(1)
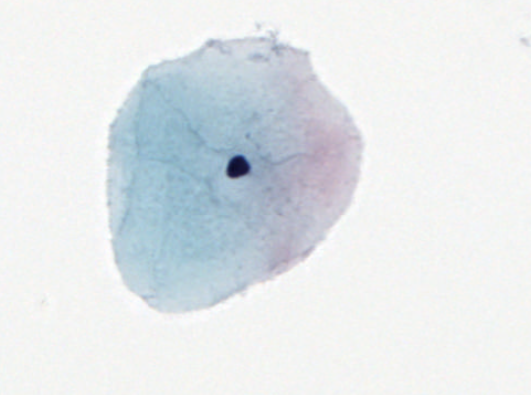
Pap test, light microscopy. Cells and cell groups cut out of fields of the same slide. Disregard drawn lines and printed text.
Read as superficial squamous cell(s).
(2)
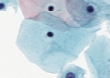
This shows superficial squamous cell(s).
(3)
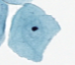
Superficial squamous cell(s). Category: normal cellular component.
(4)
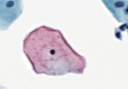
This shows superficial squamous cell(s).